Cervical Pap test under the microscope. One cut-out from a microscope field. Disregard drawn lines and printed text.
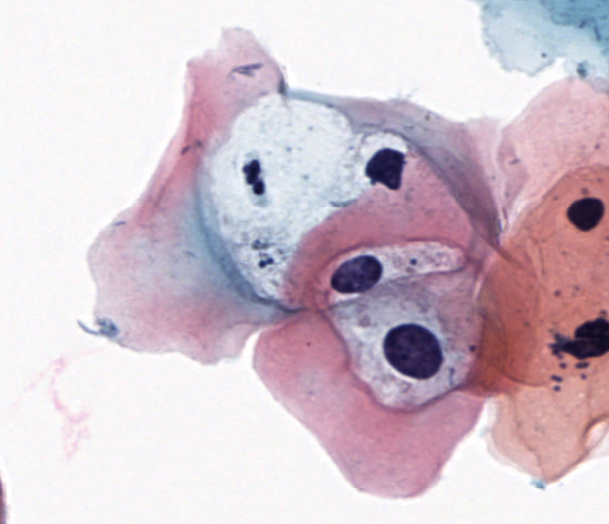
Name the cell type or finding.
Low-grade squamous intraepithelial lesion (LSIL). Category: epithelial cell abnormality, squamous.